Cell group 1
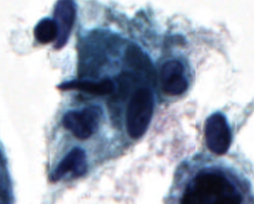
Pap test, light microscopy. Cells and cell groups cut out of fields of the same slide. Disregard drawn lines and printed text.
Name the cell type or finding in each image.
Seen here: high-grade squamous intraepithelial lesion (HSIL) (category: epithelial cell abnormality, squamous).
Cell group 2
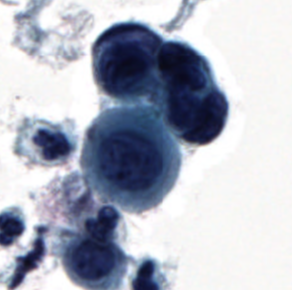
Read as high-grade squamous intraepithelial lesion (HSIL).